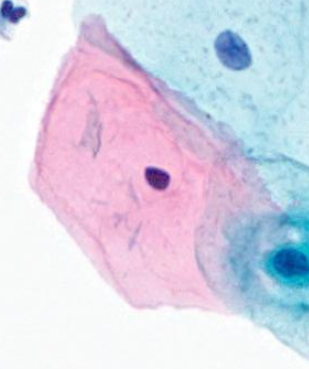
Gynecologic cytology (Pap test).
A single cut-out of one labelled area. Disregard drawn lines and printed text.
Superficial squamous cell(s).